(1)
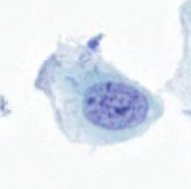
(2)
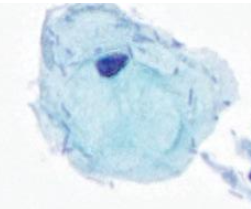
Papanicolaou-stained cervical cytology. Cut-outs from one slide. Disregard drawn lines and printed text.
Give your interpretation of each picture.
Image 1: parabasal cell(s)
Image 2: intermediate squamous cell(s)